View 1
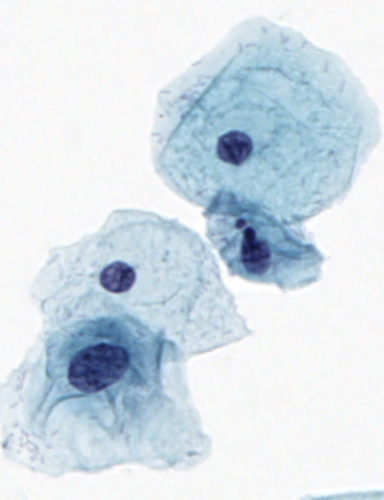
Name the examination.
Cervical Pap test under the microscope.
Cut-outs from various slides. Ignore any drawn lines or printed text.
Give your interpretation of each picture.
Read as intermediate squamous cell(s).
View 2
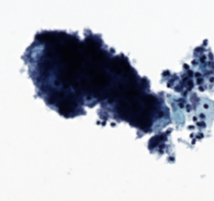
Gardnerella vaginalis (shift in flora suggestive of bacterial vaginosis). Category: organism.